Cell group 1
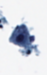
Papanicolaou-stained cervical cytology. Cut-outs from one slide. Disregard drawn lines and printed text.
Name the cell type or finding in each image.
Squamous metaplasia. Category: non-neoplastic finding.
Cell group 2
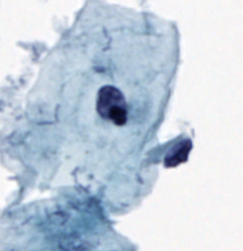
Interpretation: intermediate squamous cell(s).
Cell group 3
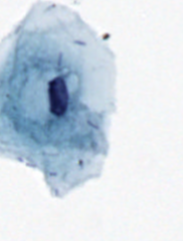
Interpretation: intermediate squamous cell(s).